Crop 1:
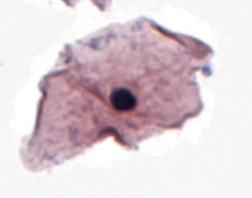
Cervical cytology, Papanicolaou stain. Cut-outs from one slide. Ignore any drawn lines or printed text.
Finding: superficial squamous cell(s)
Category: normal cellular component
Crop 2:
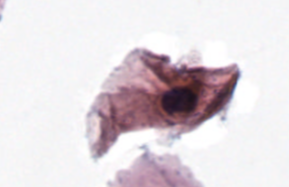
Finding: superficial squamous cell(s)
Category: normal cellular component
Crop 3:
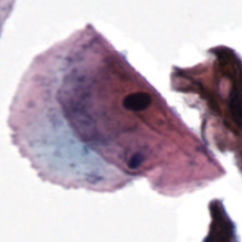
Finding: superficial squamous cell(s)
Category: normal cellular component
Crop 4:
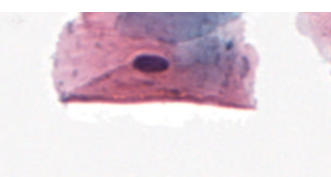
Finding: superficial squamous cell(s)
Category: normal cellular component